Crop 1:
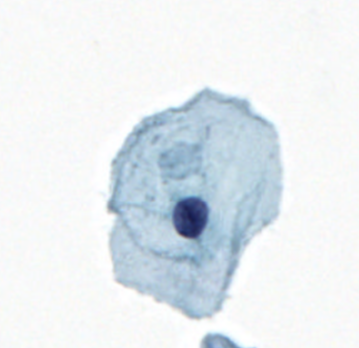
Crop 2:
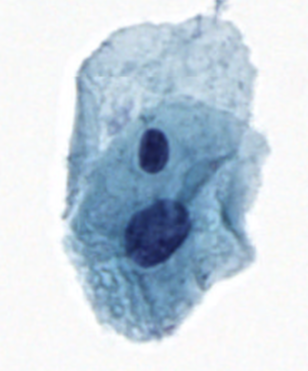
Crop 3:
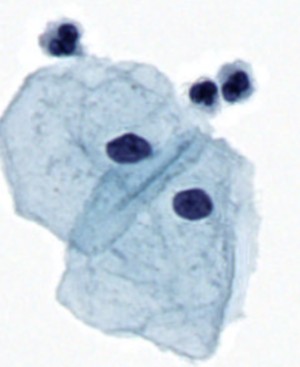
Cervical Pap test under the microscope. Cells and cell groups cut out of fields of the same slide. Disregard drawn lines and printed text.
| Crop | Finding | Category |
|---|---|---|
| 1 | intermediate squamous cell(s) | normal cellular component |
| 2 | squamous cell(s) with repair | non-neoplastic finding |
| 3 | intermediate squamous cell(s) | normal cellular component |